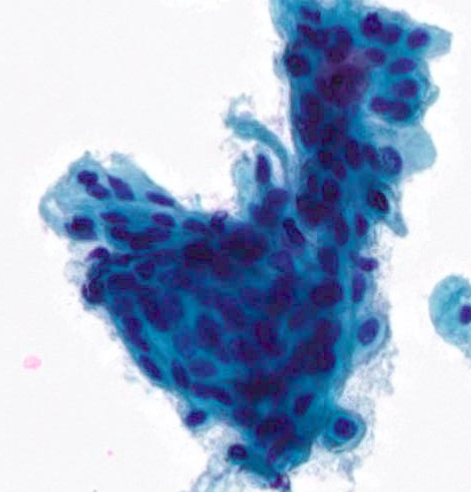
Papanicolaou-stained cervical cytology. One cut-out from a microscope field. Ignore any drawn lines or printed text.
The finding here is parabasal cell(s).